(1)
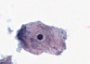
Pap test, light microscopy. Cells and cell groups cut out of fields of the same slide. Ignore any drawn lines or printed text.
This shows superficial squamous cell(s).
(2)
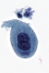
Low-grade squamous intraepithelial lesion (LSIL). Category: epithelial cell abnormality, squamous.
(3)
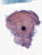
This shows superficial squamous cell(s).
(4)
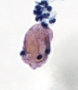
Superficial squamous cell(s). Category: normal cellular component.
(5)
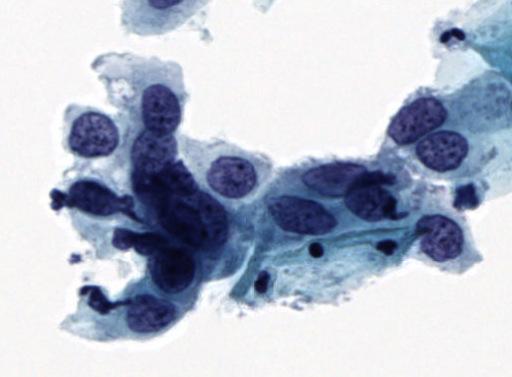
Read as high-grade squamous intraepithelial lesion (HSIL).
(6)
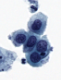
High-grade squamous intraepithelial lesion (HSIL).
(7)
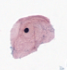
Interpretation: superficial squamous cell(s).
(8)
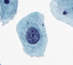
The finding here is low-grade squamous intraepithelial lesion (LSIL).